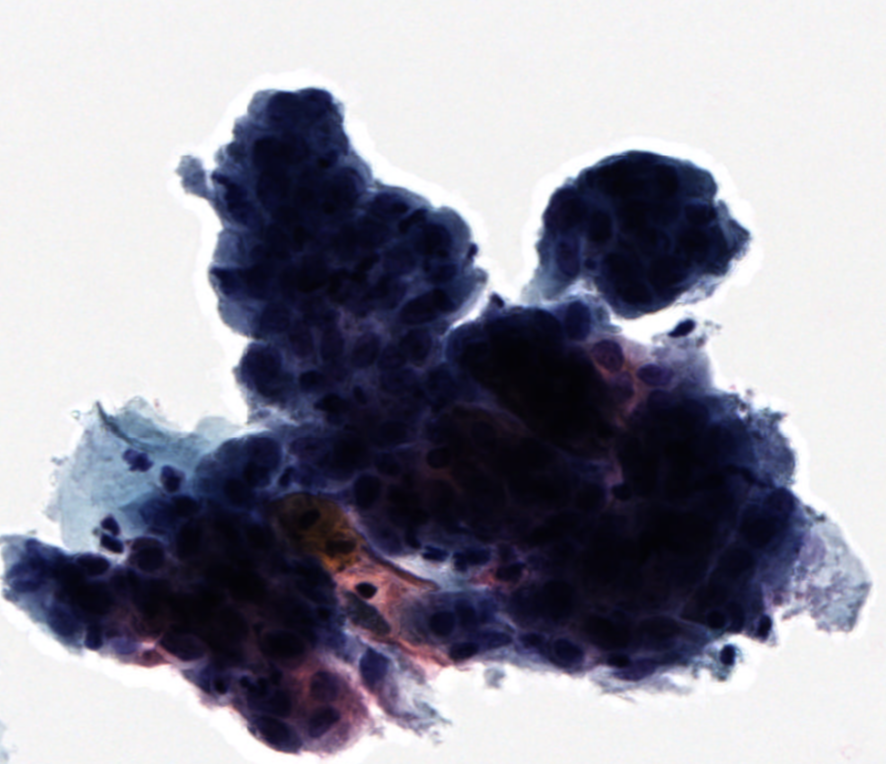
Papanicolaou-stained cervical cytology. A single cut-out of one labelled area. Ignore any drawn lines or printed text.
Finding: endometrial cells